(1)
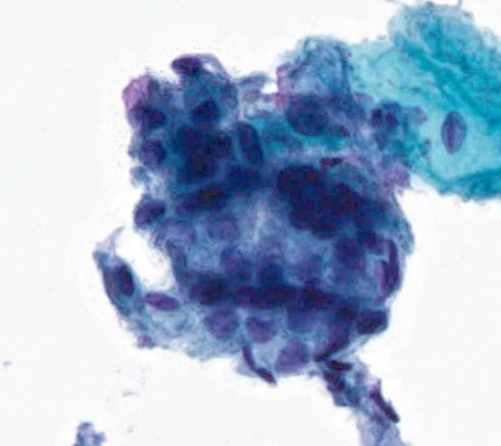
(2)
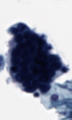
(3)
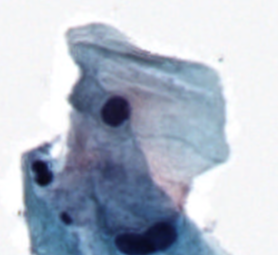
Pap test, light microscopy.
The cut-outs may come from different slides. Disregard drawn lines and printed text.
Image 1: squamous metaplasia
Image 2: endocervical glandular cell(s)
Image 3: superficial squamous cell(s)